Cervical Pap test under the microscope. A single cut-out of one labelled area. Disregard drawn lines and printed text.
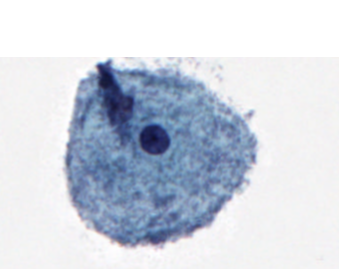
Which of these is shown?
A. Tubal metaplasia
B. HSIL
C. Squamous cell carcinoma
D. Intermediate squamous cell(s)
D. Intermediate squamous cell(s)